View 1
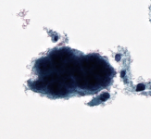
Pap test, light microscopy.
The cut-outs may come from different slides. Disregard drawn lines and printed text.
This shows adenocarcinoma, not otherwise specified.
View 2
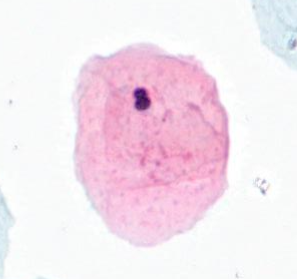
Seen here: superficial squamous cell(s) (category: normal cellular component).
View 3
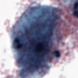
Read as Gardnerella vaginalis (shift in flora suggestive of bacterial vaginosis).
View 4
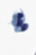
This shows endocervical glandular cell(s).
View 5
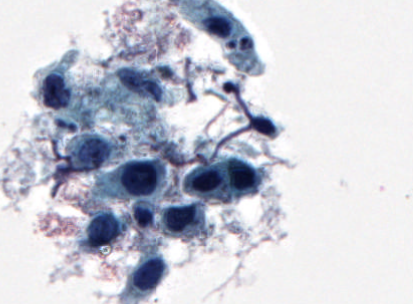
The finding here is squamous cell carcinoma (SCC).
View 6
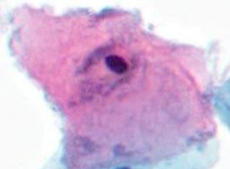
The finding here is superficial squamous cell(s).
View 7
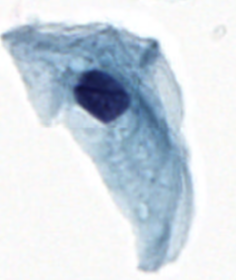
Seen here: intermediate squamous cell(s) (category: normal cellular component).
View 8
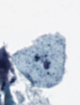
Read as intermediate squamous cell(s).